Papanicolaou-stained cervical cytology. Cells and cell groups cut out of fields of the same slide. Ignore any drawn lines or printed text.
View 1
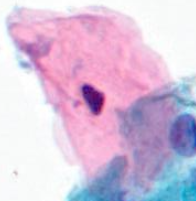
Superficial squamous cell(s).
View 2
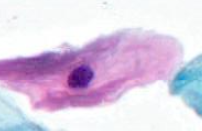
The finding here is superficial squamous cell(s).
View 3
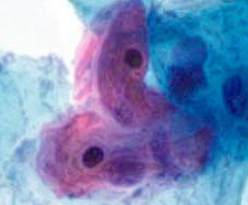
This shows superficial squamous cell(s).
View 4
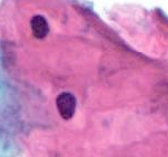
Read as superficial squamous cell(s).